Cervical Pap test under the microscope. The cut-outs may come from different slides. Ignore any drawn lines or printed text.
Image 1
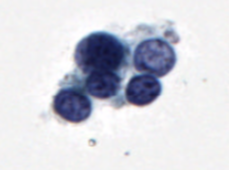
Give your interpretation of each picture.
High-grade squamous intraepithelial lesion (HSIL).
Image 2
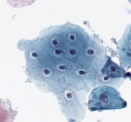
Squamous cell(s) with a perinuclear halo.
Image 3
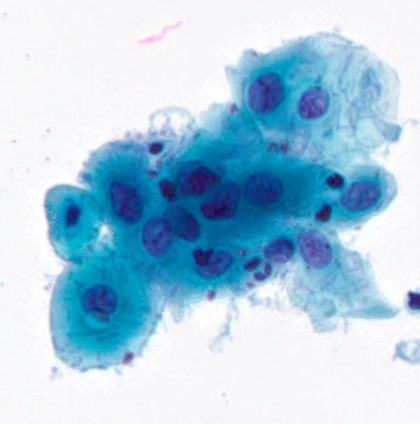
Parabasal cell(s).
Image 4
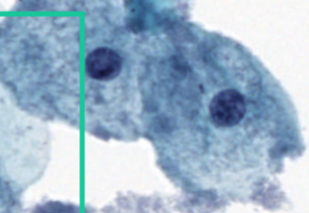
Interpretation: shift in flora suggestive of bacterial vaginosis.